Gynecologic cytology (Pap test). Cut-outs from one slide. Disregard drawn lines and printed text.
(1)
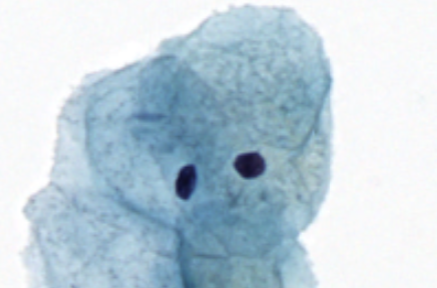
Superficial squamous cell(s).
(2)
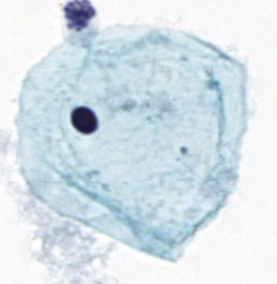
Read as superficial squamous cell(s).
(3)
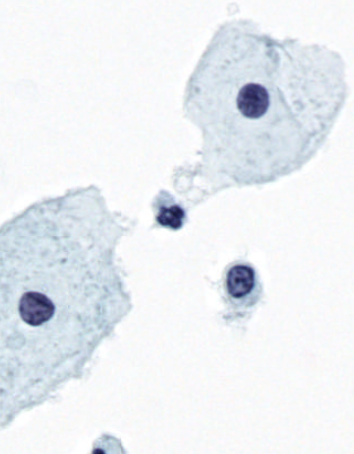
Read as intermediate squamous cell(s).